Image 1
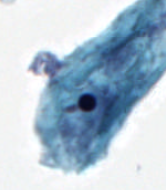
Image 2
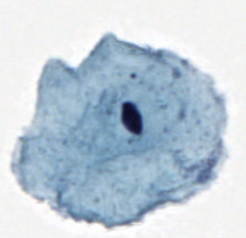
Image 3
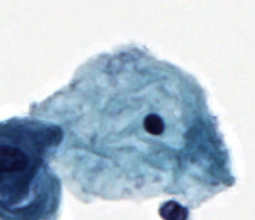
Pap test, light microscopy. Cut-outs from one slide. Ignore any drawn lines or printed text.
Image 1: superficial squamous cell(s)
Image 2: superficial squamous cell(s)
Image 3: superficial squamous cell(s)